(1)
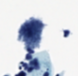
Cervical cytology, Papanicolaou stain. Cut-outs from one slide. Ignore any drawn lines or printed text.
Seen here: bacteria morphologically consistent with Actinomyces spp. (category: organism).
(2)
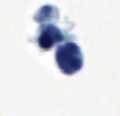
The finding here is neutrophil(s).
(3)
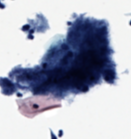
This shows bacteria morphologically consistent with Actinomyces spp.
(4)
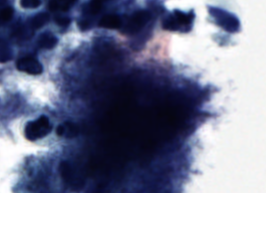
Bacteria morphologically consistent with Actinomyces spp. Category: organism.